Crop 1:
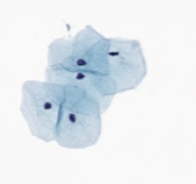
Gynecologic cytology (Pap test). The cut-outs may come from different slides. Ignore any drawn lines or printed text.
Seen here: superficial squamous cell(s) (category: normal cellular component).
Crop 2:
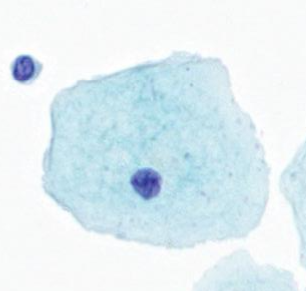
Interpretation: intermediate squamous cell(s).
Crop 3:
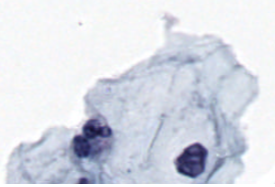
Read as intermediate squamous cell(s).
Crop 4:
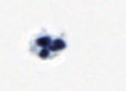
This shows neutrophil(s).